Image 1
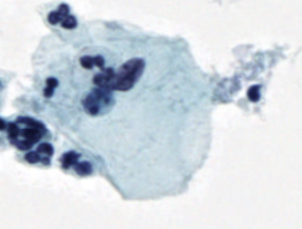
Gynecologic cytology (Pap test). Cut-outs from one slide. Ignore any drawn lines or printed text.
This shows intermediate squamous cell(s).
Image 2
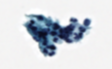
This shows endocervical cell(s).